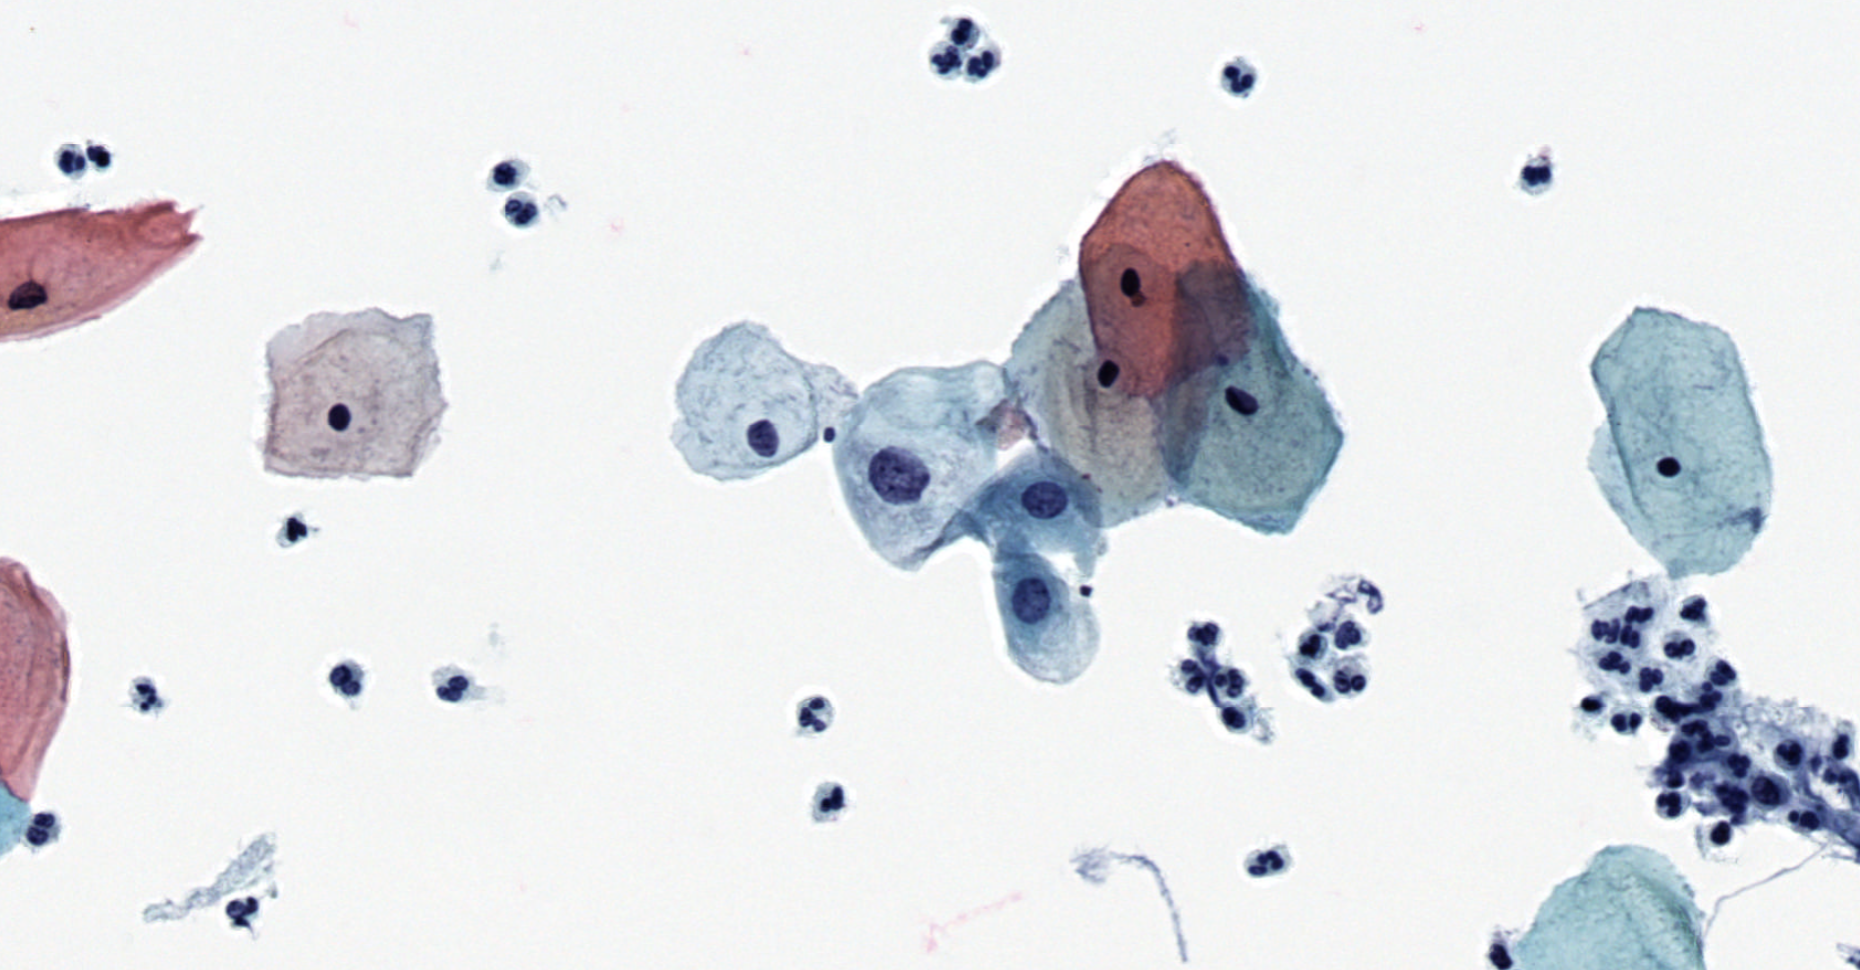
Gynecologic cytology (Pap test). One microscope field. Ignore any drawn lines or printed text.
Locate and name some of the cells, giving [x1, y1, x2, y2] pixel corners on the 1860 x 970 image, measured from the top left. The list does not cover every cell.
Superficial squamous cell(s) at [236, 313, 481, 552]
Intermediate squamous cell(s) at [671, 324, 854, 495]
Squamous metaplasia at [962, 423, 1130, 740]
Superficial squamous cell(s) at [1023, 134, 1377, 440]
Superficial squamous cell(s) at [1488, 252, 1853, 584]